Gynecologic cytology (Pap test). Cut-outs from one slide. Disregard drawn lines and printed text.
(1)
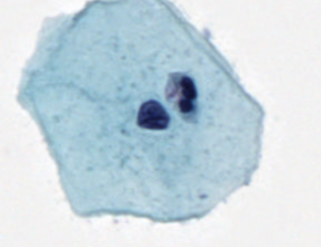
The finding here is intermediate squamous cell(s).
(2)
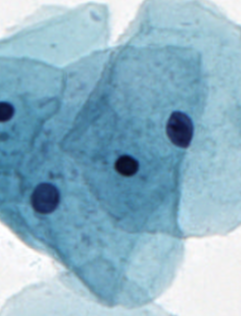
Superficial squamous cell(s). Category: normal cellular component.
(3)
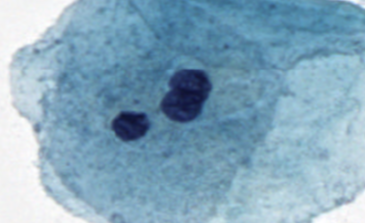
Read as intermediate squamous cell(s).
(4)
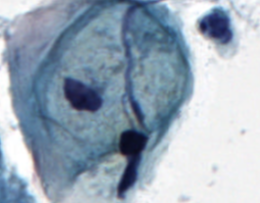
Read as superficial squamous cell(s).
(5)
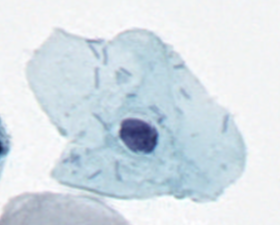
Seen here: intermediate squamous cell(s) (category: normal cellular component).